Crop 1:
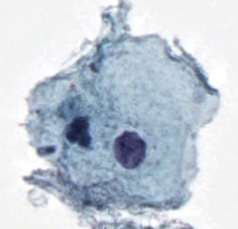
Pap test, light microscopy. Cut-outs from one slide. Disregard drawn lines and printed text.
Intermediate squamous cell(s).
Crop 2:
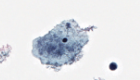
Seen here: shift in flora suggestive of bacterial vaginosis (category: organism).
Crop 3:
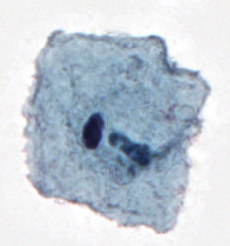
This shows superficial squamous cell(s).
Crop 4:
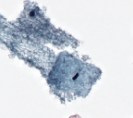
This shows shift in flora suggestive of bacterial vaginosis.
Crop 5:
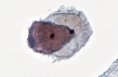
Interpretation: shift in flora suggestive of bacterial vaginosis.